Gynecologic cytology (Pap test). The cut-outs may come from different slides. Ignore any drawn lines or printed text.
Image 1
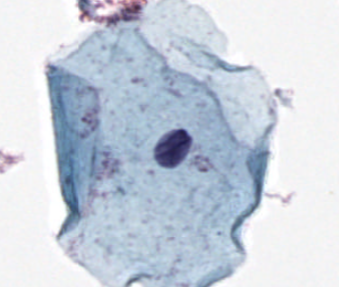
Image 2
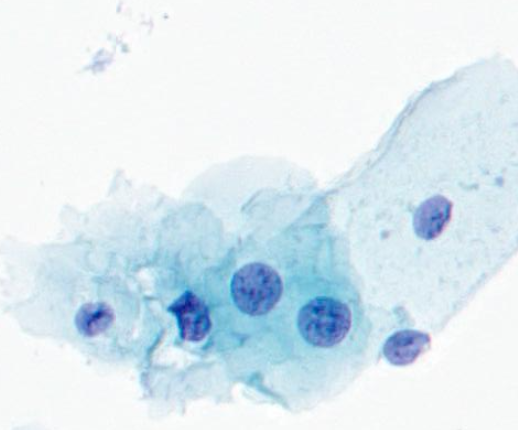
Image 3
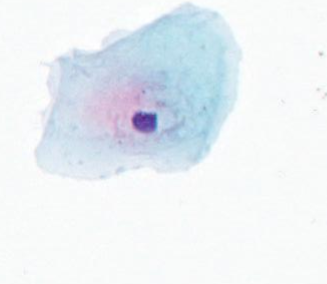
{"image_1": "intermediate squamous cell(s)", "image_2": "intermediate squamous cell(s)", "image_3": "intermediate squamous cell(s)"}